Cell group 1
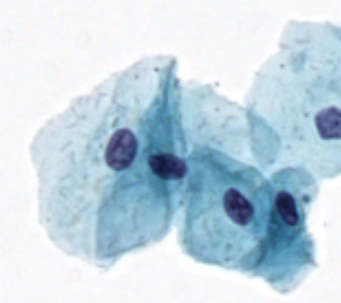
Papanicolaou-stained cervical cytology.
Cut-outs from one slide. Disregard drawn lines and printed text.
Finding: intermediate squamous cell(s)
Category: normal cellular component
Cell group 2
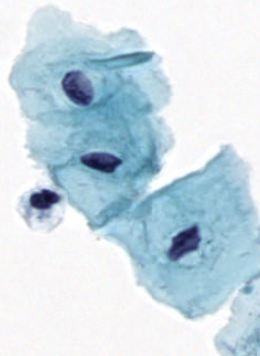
Finding: intermediate squamous cell(s)
Category: normal cellular component
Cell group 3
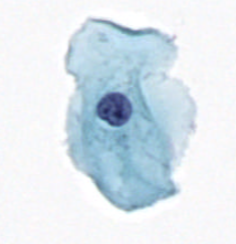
Finding: intermediate squamous cell(s)
Category: normal cellular component
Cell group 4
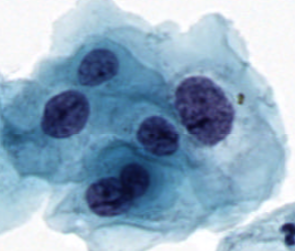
Finding: ASC-US
Category: epithelial cell abnormality, squamous
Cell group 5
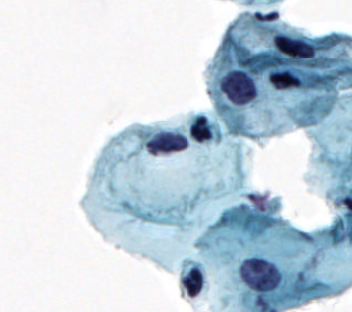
Finding: intermediate squamous cell(s)
Category: normal cellular component
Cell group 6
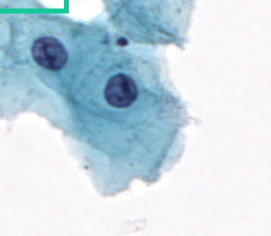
Finding: intermediate squamous cell(s)
Category: normal cellular component
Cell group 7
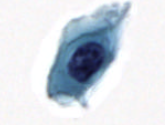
Finding: ASC-US
Category: epithelial cell abnormality, squamous
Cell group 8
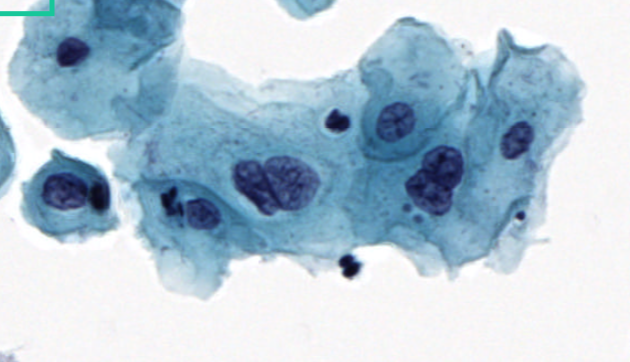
Finding: ASC-US
Category: epithelial cell abnormality, squamous